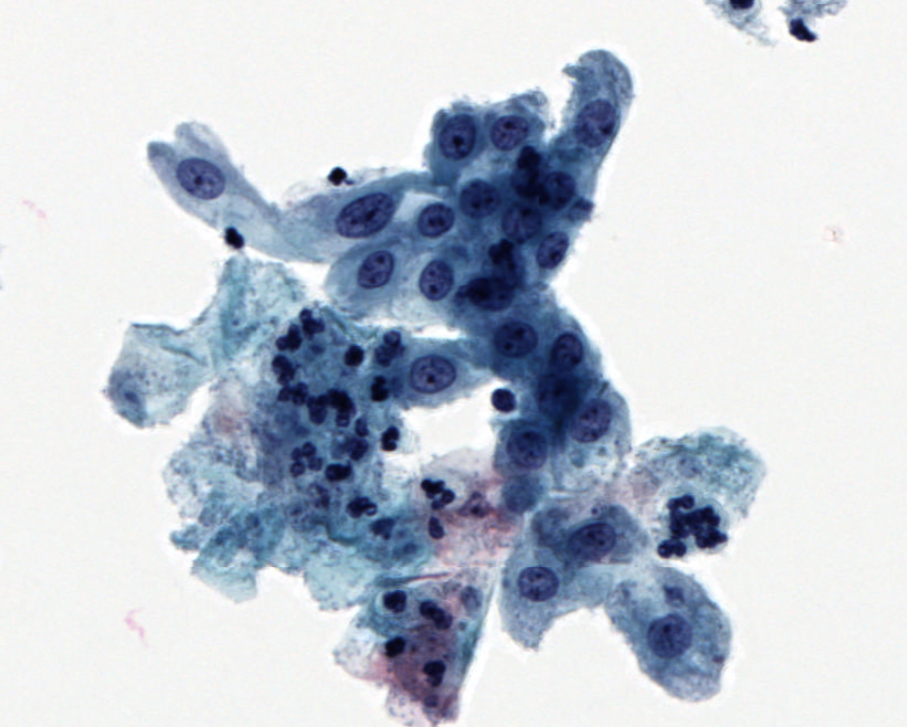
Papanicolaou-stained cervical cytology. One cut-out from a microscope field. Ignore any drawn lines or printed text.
{"finding": "squamous metaplasia", "category": "non-neoplastic finding"}